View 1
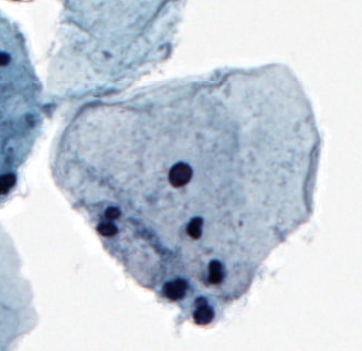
Pap test, light microscopy.
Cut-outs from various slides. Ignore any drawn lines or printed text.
{"finding": "superficial squamous cell(s)", "category": "normal cellular component"}
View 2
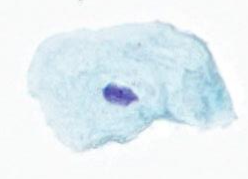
{"finding": "intermediate squamous cell(s)", "category": "normal cellular component"}
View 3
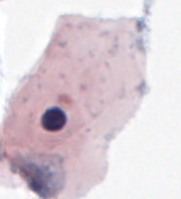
{"finding": "superficial squamous cell(s)", "category": "normal cellular component"}
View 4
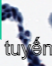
{"finding": "endocervical cell(s)", "category": "normal cellular component"}
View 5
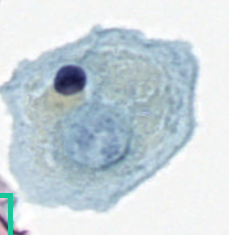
{"finding": "superficial squamous cell(s)", "category": "normal cellular component"}